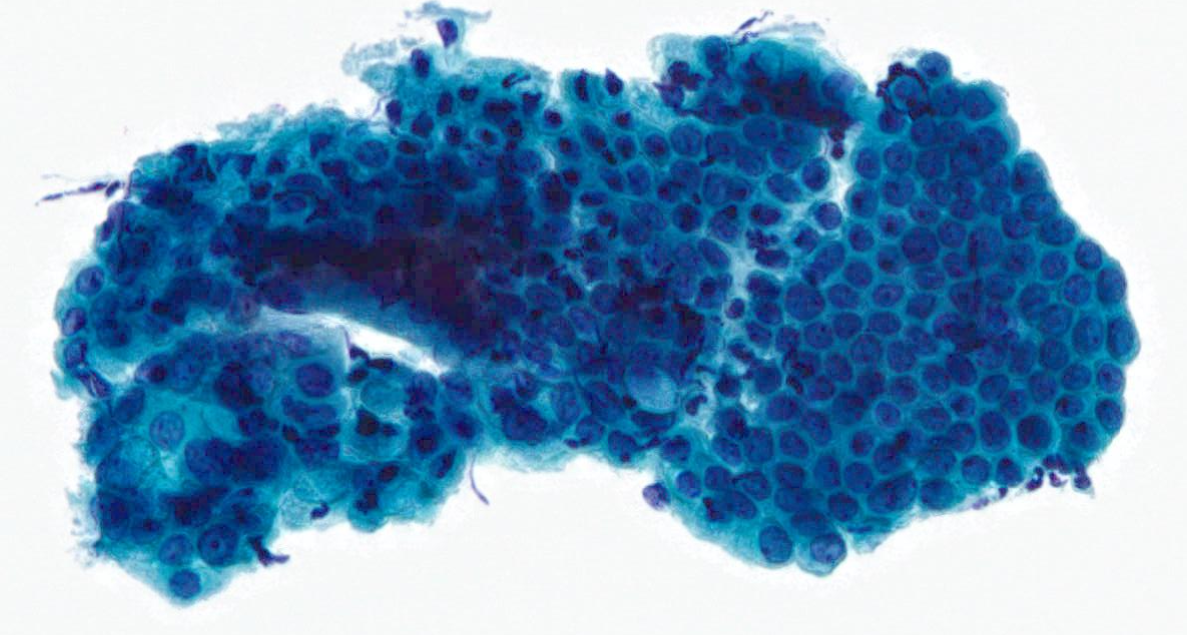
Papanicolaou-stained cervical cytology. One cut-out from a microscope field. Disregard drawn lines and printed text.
{"finding": "endocervical cell(s)", "category": "normal cellular component"}